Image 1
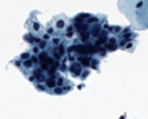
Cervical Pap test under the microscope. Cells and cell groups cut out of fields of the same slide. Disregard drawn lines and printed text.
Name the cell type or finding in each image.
Parabasal cell(s). Category: normal cellular component.
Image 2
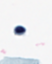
This shows high-grade squamous intraepithelial lesion (HSIL).
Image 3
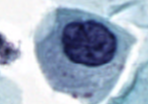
Read as high-grade squamous intraepithelial lesion (HSIL).
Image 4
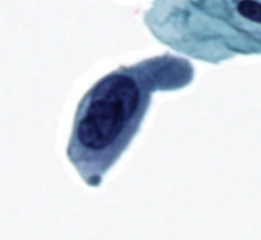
Seen here: high-grade squamous intraepithelial lesion (HSIL) (category: epithelial cell abnormality, squamous).
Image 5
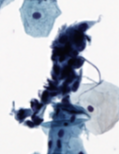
Atypical squamous cells of undetermined significance (ASC-US). Category: epithelial cell abnormality, squamous.
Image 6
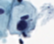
Read as high-grade squamous intraepithelial lesion (HSIL).